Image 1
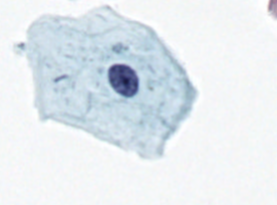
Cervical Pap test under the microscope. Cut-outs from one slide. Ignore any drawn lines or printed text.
Finding: intermediate squamous cell(s)
Category: normal cellular component
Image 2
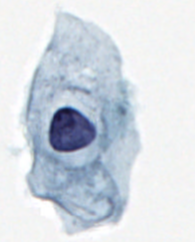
Finding: atypical squamous cells of undetermined significance (ASC-US)
Category: epithelial cell abnormality, squamous